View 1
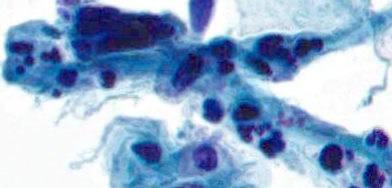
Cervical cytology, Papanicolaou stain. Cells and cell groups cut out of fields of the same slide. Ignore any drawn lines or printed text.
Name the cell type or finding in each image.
High-grade squamous intraepithelial lesion (HSIL).
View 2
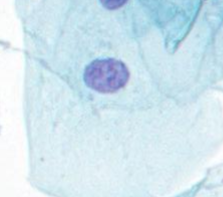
The finding here is intermediate squamous cell(s).
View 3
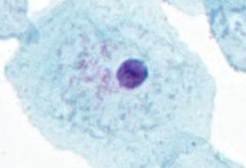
Read as intermediate squamous cell(s).